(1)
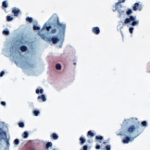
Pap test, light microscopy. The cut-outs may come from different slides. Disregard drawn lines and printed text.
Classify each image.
Interpretation: squamous cell(s) with a perinuclear halo.
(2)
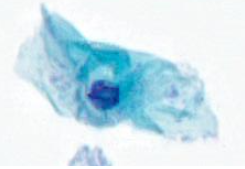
Read as intermediate squamous cell(s).